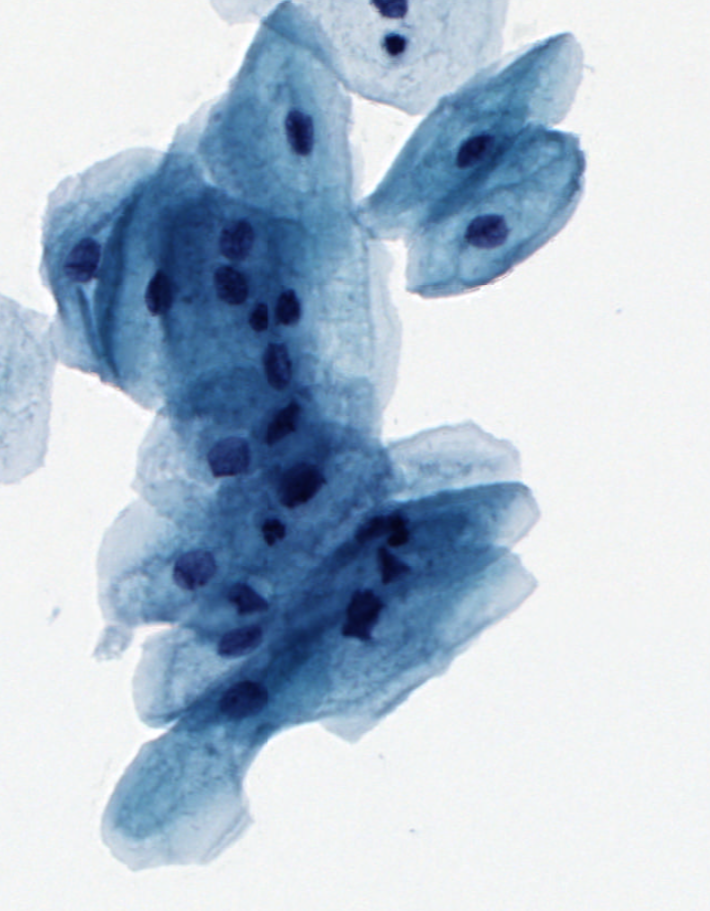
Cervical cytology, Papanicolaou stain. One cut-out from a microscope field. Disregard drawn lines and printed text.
Finding: intermediate squamous cell(s)
Category: normal cellular component